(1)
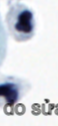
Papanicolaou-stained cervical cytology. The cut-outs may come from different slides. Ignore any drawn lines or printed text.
Finding: neutrophil(s)
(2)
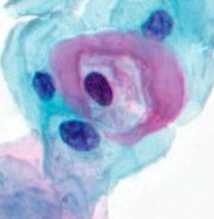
Finding: LSIL
Category: epithelial cell abnormality, squamous
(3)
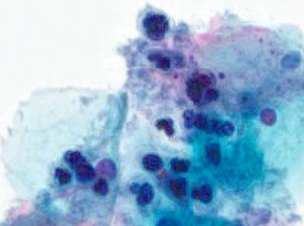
Finding: neutrophil(s)
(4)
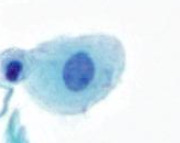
Finding: intermediate squamous cell(s)
Category: normal cellular component
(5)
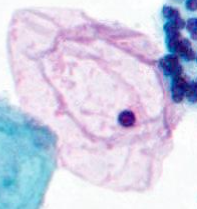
Finding: superficial squamous cell(s)
Category: normal cellular component
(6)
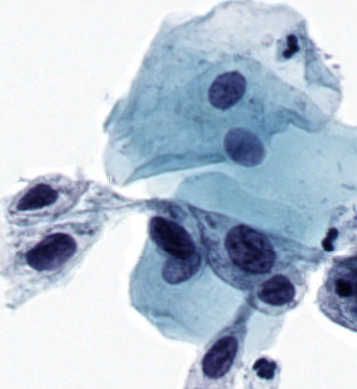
Finding: atypical squamous cells of undetermined significance (ASC-US)
Category: epithelial cell abnormality, squamous